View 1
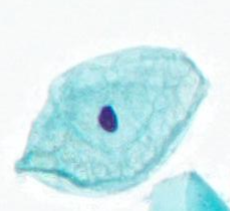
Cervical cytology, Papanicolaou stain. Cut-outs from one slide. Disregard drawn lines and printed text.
{"finding": "superficial squamous cell(s)", "category": "normal cellular component"}
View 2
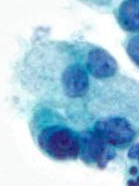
{"finding": "endocervical cell(s)", "category": "normal cellular component"}